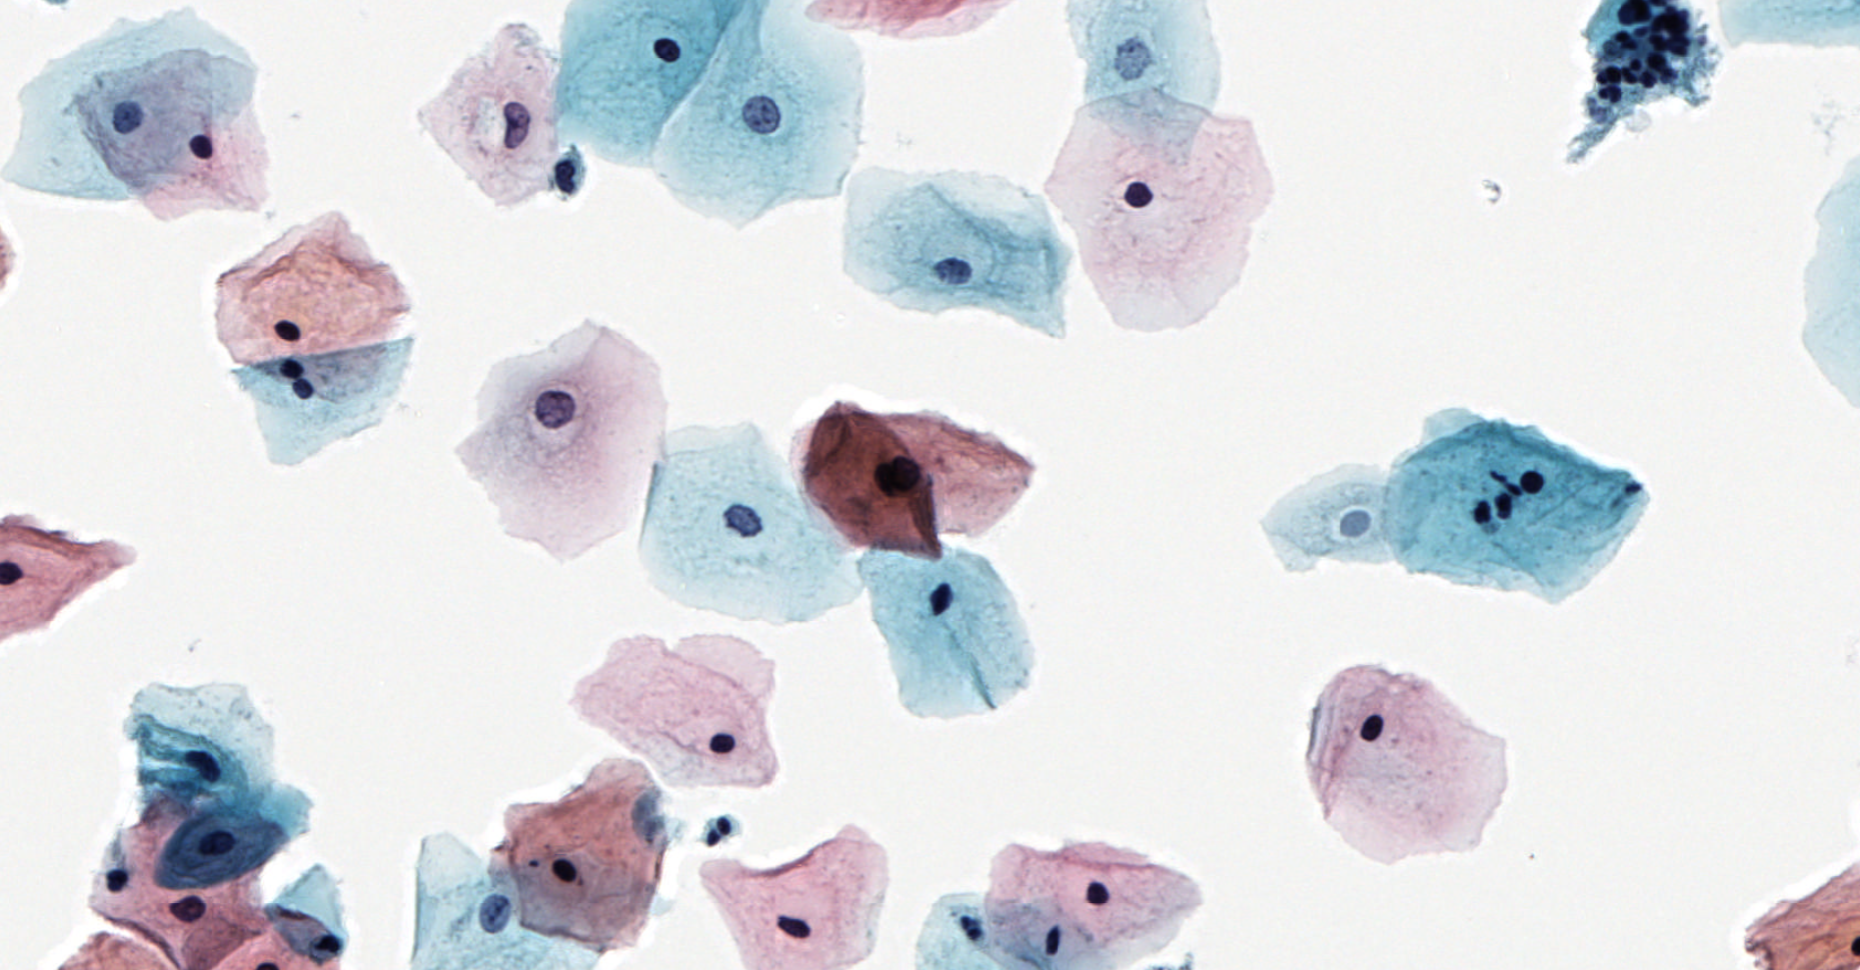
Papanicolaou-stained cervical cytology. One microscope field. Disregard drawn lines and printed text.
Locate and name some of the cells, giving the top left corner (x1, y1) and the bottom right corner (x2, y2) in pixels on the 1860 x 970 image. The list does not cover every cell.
- x1=183, y1=208, x2=500, y2=511: superficial squamous cell(s)
- x1=1018, y1=58, x2=1308, y2=305: superficial squamous cell(s)
- x1=1364, y1=341, x2=1704, y2=676: superficial squamous cell(s)